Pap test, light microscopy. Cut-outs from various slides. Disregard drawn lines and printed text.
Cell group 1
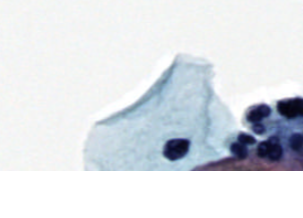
Finding: superficial squamous cell(s)
Category: normal cellular component
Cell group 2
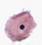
Finding: superficial squamous cell(s)
Category: normal cellular component